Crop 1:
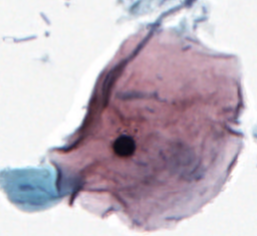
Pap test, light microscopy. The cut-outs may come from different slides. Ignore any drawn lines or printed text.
Interpretation: superficial squamous cell(s).
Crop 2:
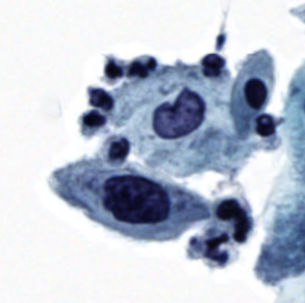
High-grade squamous intraepithelial lesion (HSIL).
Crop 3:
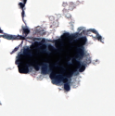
The finding here is high-grade squamous intraepithelial lesion (HSIL).
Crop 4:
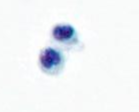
The finding here is neutrophil(s).
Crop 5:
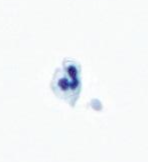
The finding here is neutrophil(s).